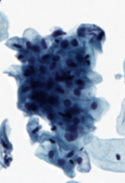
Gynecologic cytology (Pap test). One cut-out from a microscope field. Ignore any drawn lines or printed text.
Interpretation: ASC-US.